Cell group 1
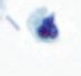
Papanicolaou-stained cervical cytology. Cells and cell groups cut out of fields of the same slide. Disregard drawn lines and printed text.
{"finding": "neutrophil(s)"}
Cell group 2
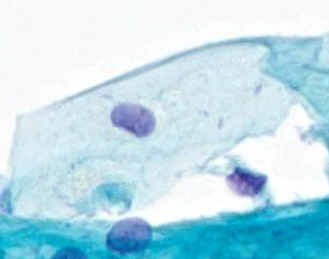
{"finding": "intermediate squamous cell(s)", "category": "normal cellular component"}